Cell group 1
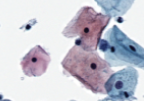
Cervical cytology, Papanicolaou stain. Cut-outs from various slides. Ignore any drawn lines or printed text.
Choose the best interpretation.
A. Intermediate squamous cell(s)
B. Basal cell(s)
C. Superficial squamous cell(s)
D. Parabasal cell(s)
C. Superficial squamous cell(s)
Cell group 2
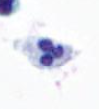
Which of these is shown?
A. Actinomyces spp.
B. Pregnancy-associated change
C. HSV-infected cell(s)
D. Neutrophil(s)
D. Neutrophil(s)
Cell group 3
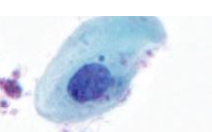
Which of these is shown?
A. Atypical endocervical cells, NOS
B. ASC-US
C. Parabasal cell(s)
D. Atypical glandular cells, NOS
B. ASC-US